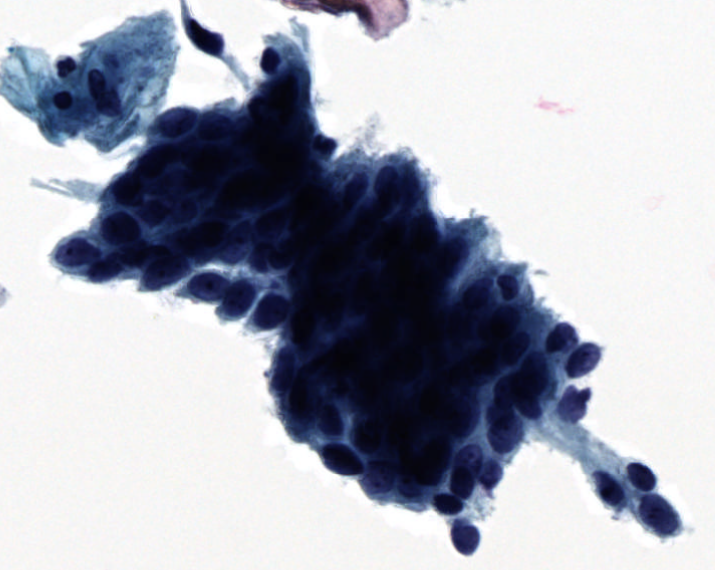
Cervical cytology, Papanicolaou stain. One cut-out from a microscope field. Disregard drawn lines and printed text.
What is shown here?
Read as HSIL.